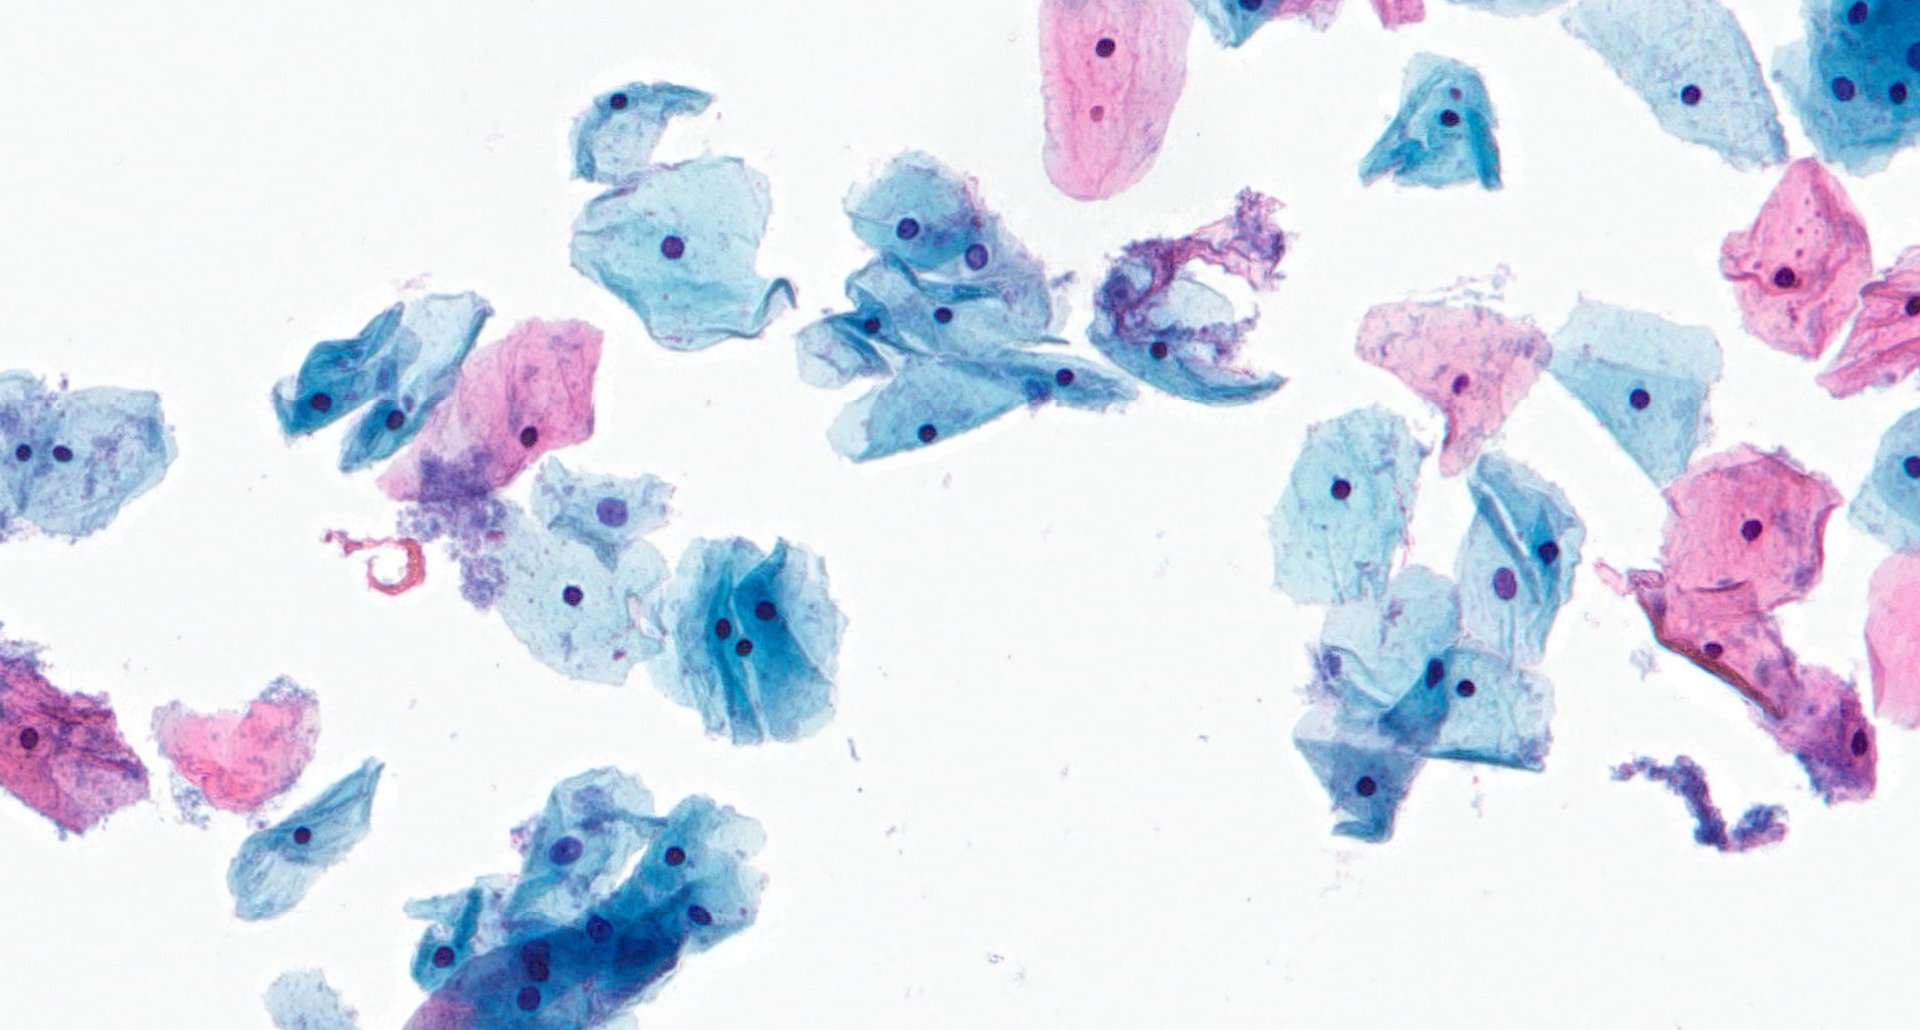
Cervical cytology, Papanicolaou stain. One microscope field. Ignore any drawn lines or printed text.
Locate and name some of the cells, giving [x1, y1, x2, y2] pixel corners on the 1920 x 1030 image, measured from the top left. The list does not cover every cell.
1. Superficial squamous cell(s): [218, 728, 420, 940]
2. Intermediate squamous cell(s): [524, 441, 690, 566]
3. Superficial squamous cell(s): [558, 142, 837, 365]
4. Superficial squamous cell(s): [1259, 394, 1438, 632]
5. Superficial squamous cell(s): [1520, 277, 1751, 524]